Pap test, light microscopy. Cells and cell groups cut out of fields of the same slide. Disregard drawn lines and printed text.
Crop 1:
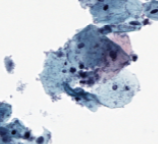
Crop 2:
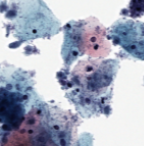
Crop 1: shift in flora suggestive of bacterial vaginosis
Crop 2: shift in flora suggestive of bacterial vaginosis